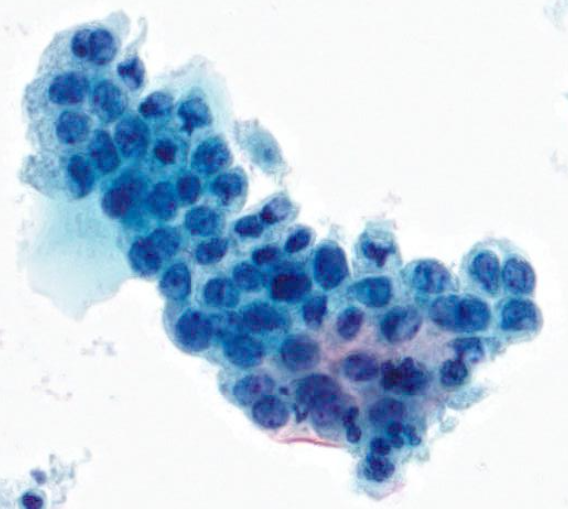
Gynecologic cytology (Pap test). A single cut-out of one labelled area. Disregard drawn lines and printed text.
Finding: endocervical cell(s)
Category: normal cellular component